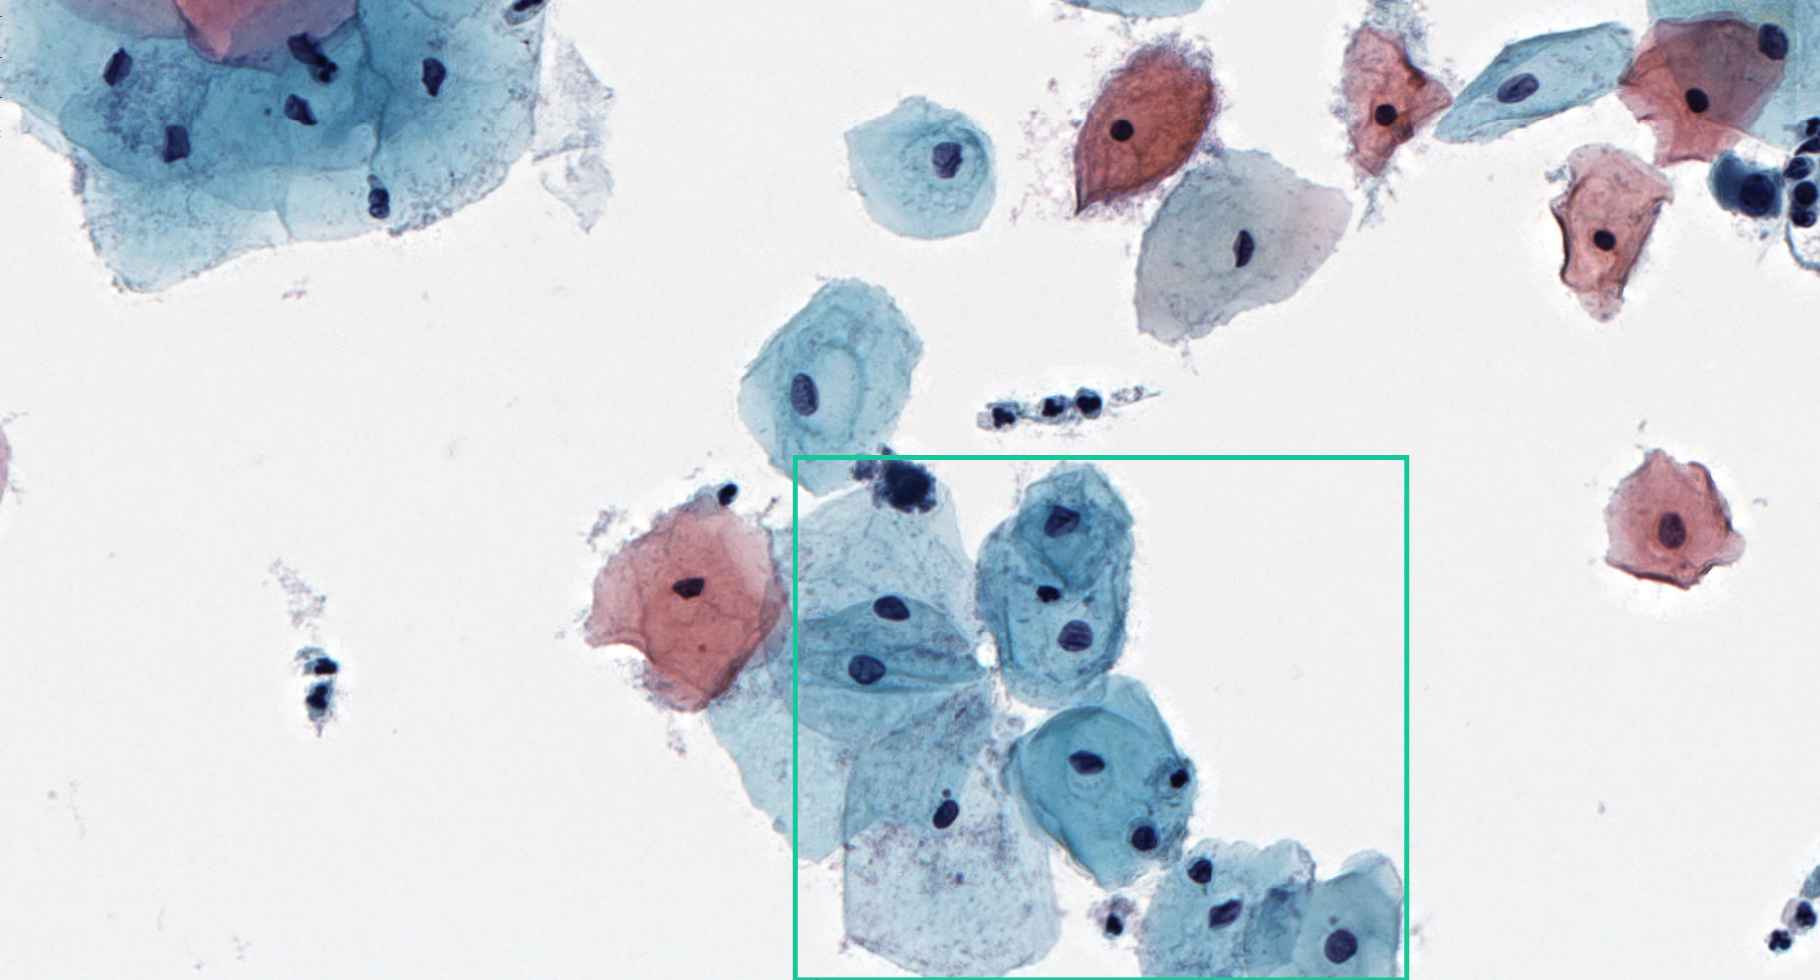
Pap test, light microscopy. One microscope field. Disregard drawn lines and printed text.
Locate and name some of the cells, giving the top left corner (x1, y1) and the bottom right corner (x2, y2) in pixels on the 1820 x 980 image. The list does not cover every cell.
Superficial squamous cell(s) at x1=579, y1=489, x2=783, y2=718
Intermediate squamous cell(s) at x1=795, y1=458, x2=1407, y2=980
Superficial squamous cell(s) at x1=1058, y1=27, x2=1224, y2=205
Superficial squamous cell(s) at x1=1310, y1=5, x2=1452, y2=193
Superficial squamous cell(s) at x1=1530, y1=137, x2=1693, y2=337
Superficial squamous cell(s) at x1=1599, y1=407, x2=1780, y2=662